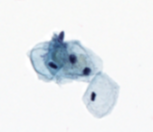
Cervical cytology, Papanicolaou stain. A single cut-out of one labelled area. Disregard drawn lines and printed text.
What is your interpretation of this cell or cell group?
This shows intermediate squamous cell(s).